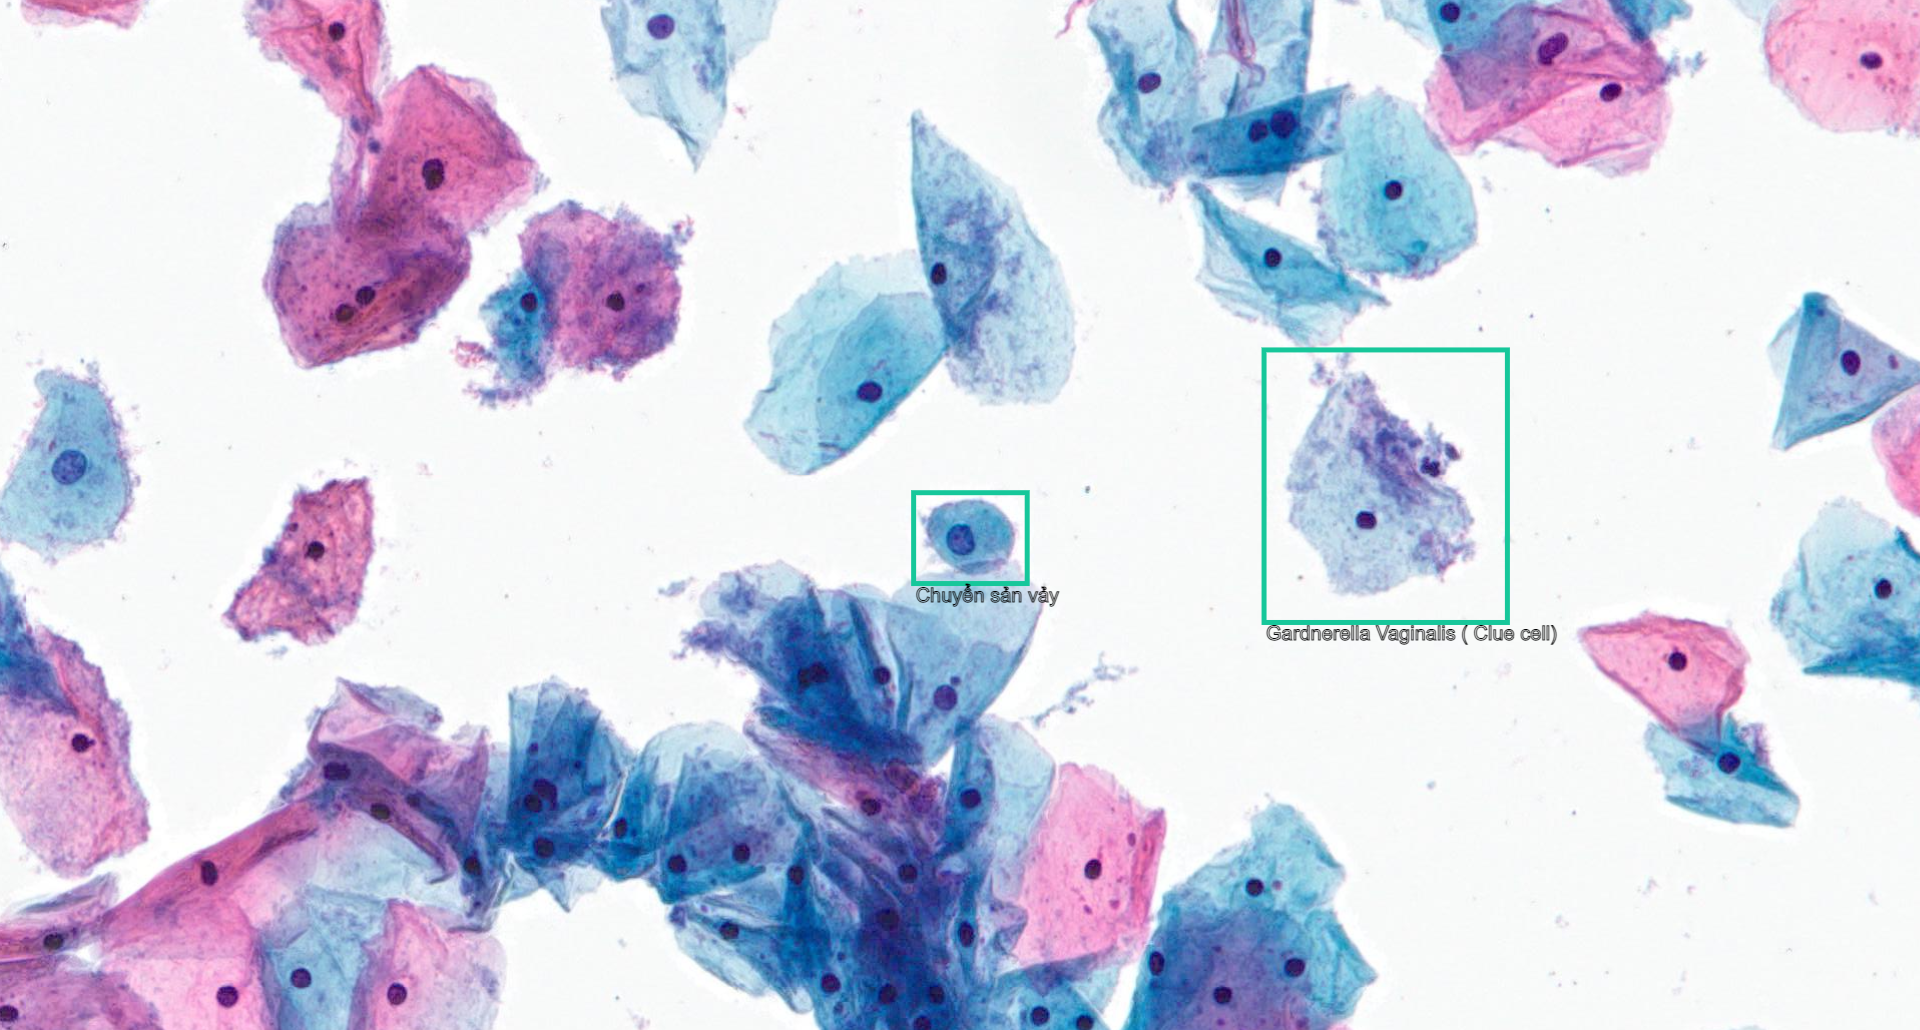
Gynecologic cytology (Pap test).
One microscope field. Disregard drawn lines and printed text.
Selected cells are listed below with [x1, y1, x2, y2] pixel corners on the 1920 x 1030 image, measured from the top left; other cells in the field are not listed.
1. Superficial squamous cell(s): [208, 459, 420, 658]
2. Gardnerella vaginalis: [516, 183, 727, 408]
3. Squamous metaplasia: [914, 493, 1027, 584]
4. Gardnerella vaginalis: [1264, 350, 1507, 622]
5. Superficial squamous cell(s): [1313, 63, 1498, 319]